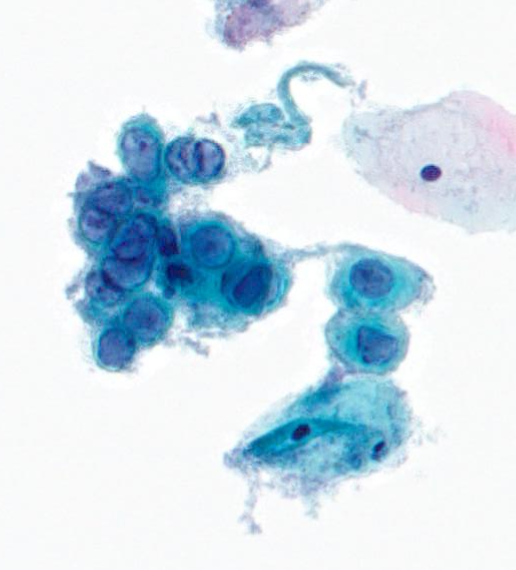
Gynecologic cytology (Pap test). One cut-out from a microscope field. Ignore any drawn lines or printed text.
Interpretation: cell(s) infected with herpes simplex virus (HSV).